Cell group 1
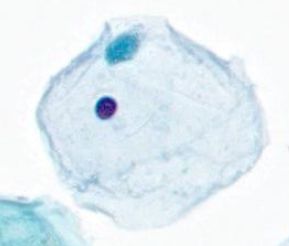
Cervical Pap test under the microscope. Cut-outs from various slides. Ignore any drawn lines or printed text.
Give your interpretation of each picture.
This shows superficial squamous cell(s).
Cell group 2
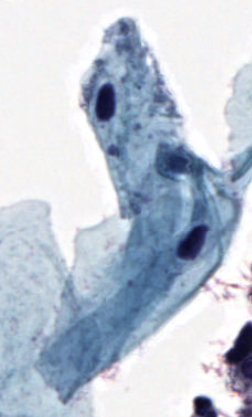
Read as intermediate squamous cell(s).
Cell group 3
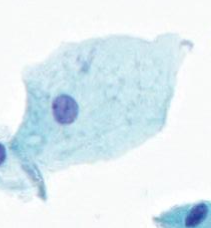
Seen here: intermediate squamous cell(s) (category: normal cellular component).
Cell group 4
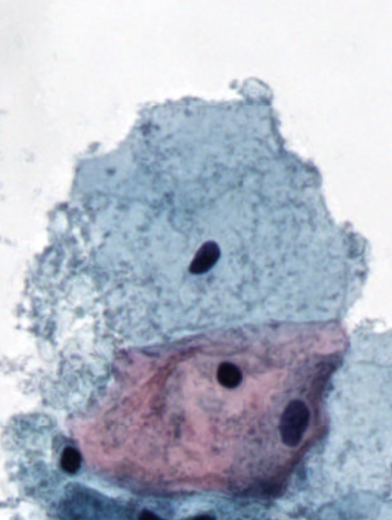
The finding here is superficial squamous cell(s).